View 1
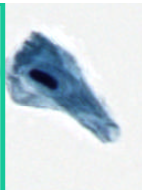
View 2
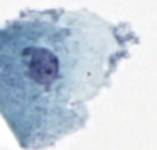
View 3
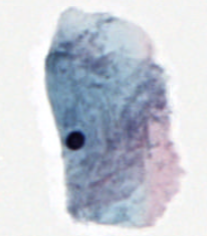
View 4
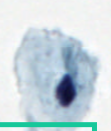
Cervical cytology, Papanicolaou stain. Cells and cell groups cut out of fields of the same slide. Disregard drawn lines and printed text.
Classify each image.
View 1: superficial squamous cell(s)
View 2: intermediate squamous cell(s)
View 3: superficial squamous cell(s)
View 4: superficial squamous cell(s)